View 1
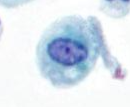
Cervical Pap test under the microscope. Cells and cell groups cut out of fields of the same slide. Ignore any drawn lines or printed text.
Interpretation: histiocyte(s).
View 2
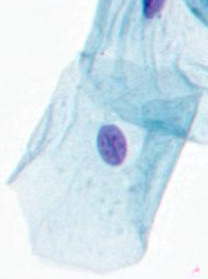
The finding here is intermediate squamous cell(s).